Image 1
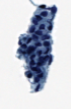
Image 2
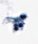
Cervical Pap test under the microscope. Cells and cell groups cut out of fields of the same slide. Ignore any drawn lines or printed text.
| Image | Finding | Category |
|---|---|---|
| 1 | neutrophil(s) | - |
| 2 | neutrophil(s) | - |